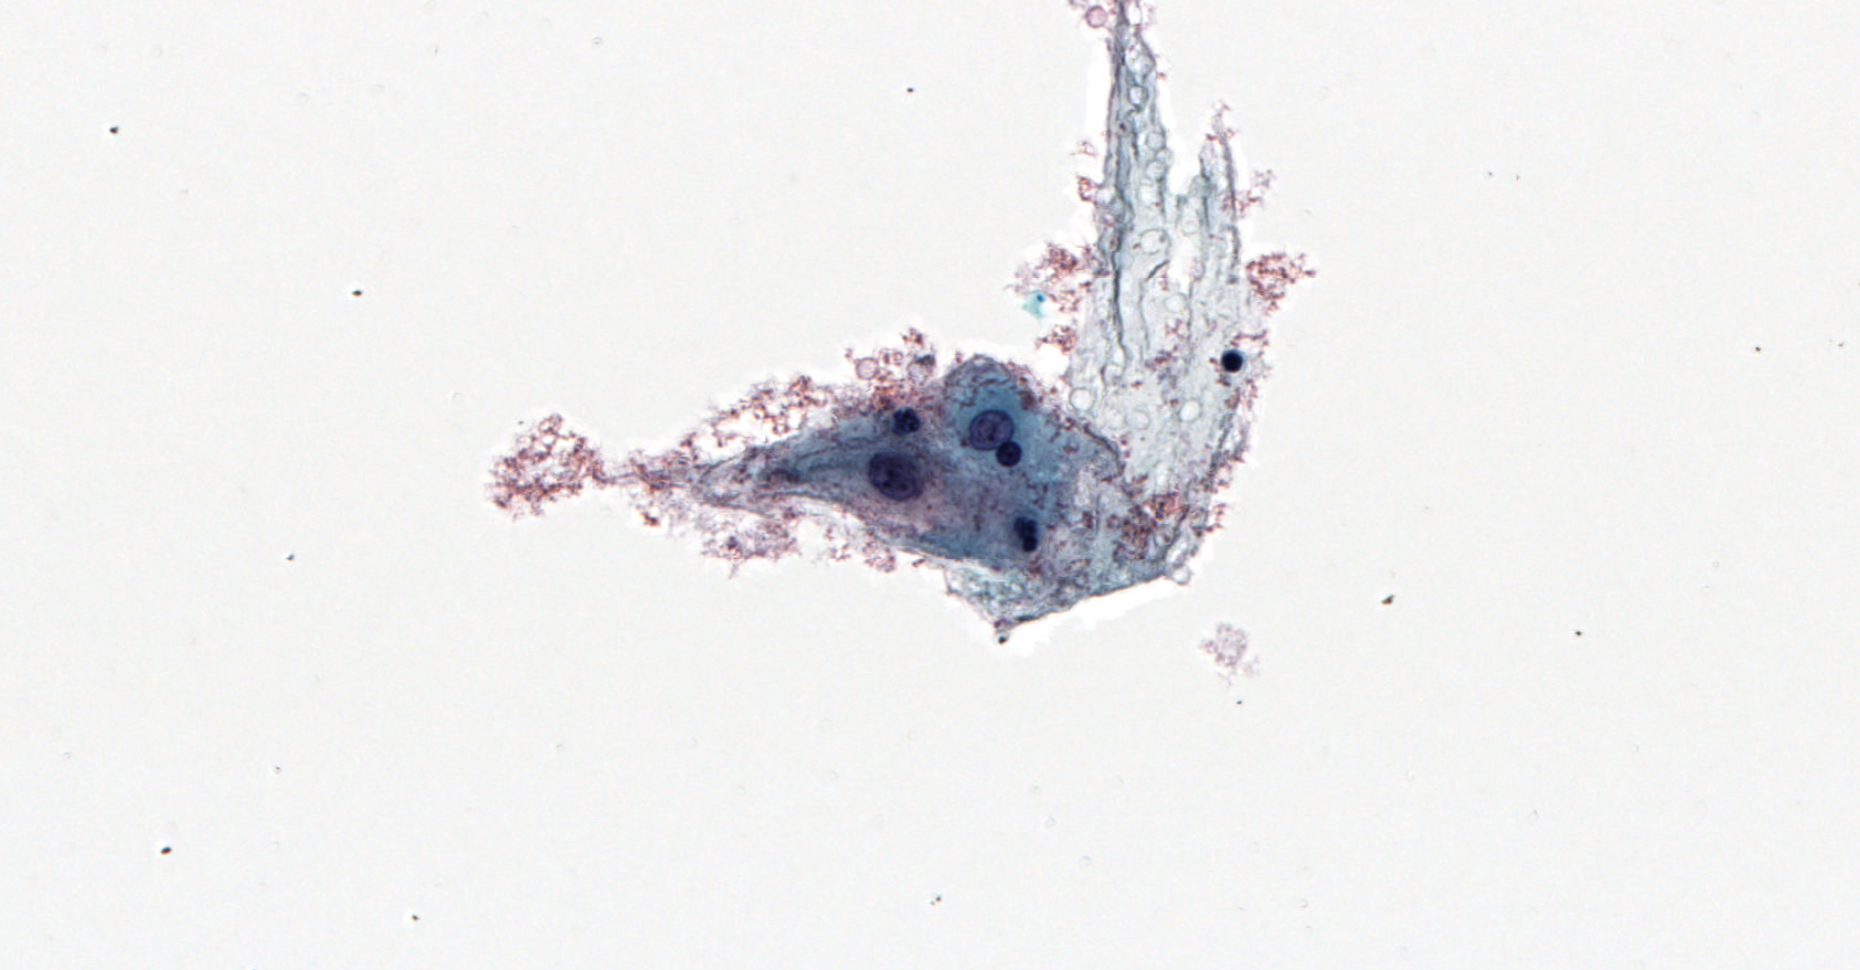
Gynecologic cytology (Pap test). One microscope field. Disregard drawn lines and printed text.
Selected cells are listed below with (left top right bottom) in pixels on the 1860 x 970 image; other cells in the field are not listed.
1. Intermediate squamous cell(s): (942 331 1119 533)